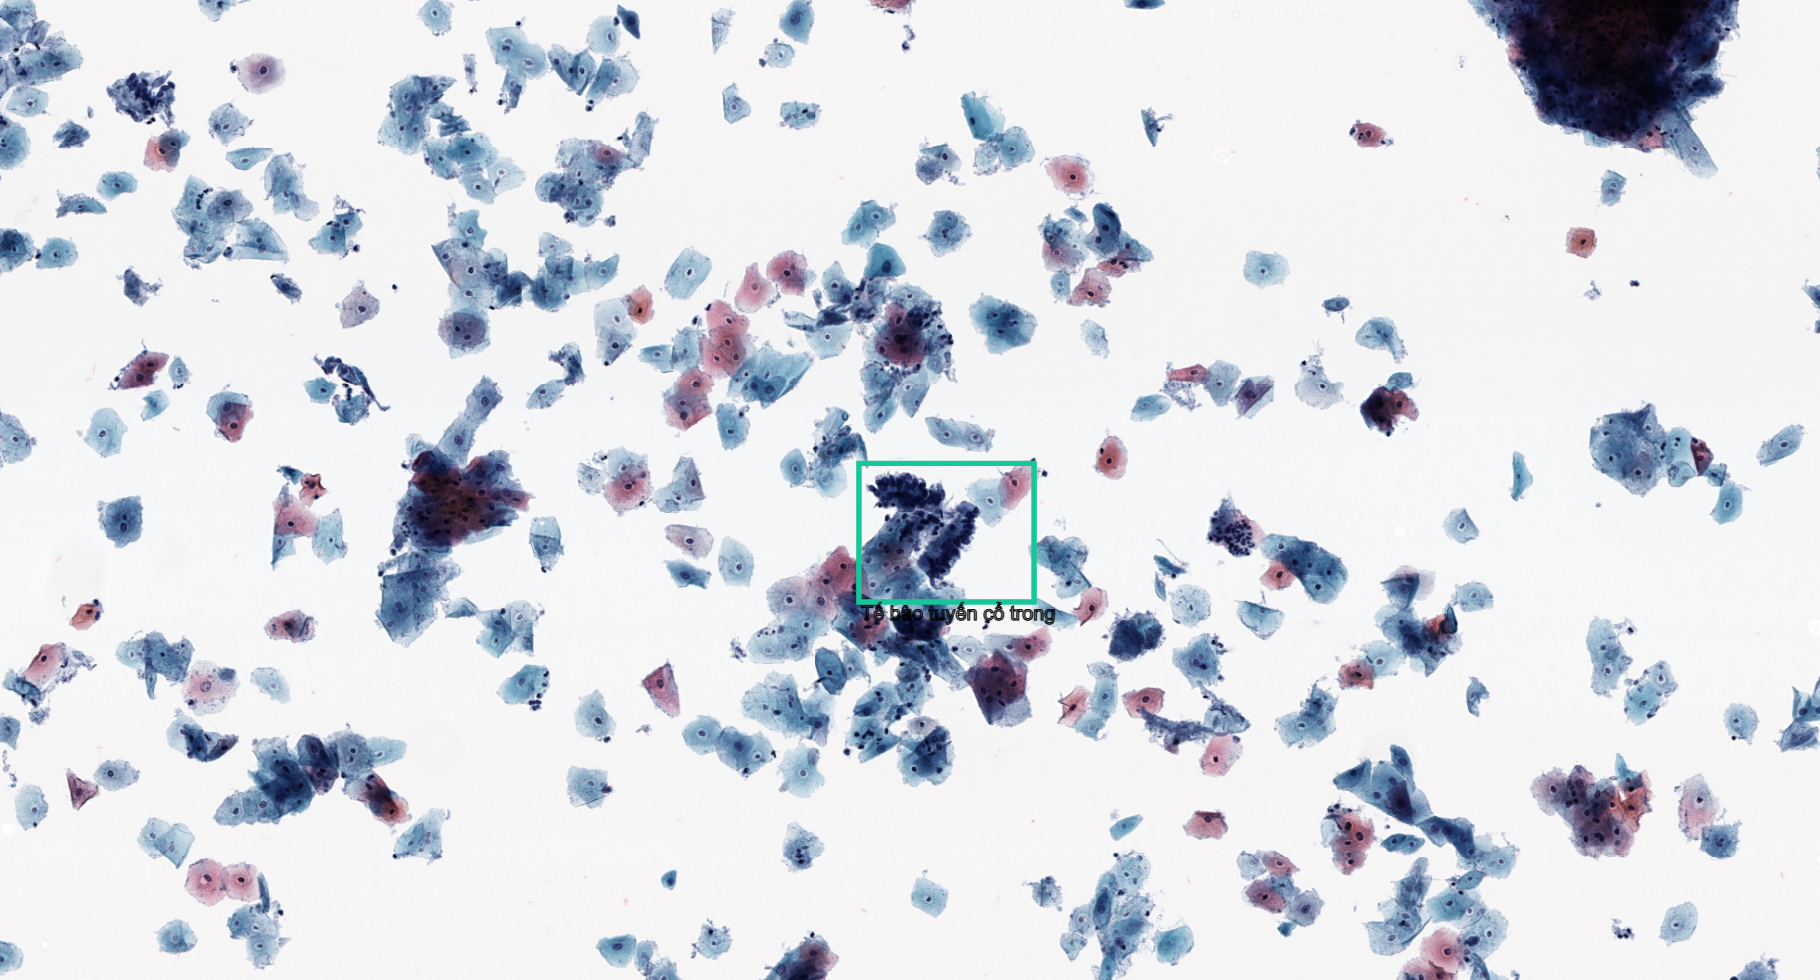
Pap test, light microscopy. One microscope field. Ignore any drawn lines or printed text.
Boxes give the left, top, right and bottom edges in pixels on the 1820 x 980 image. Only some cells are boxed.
1. Squamous cell(s) with a perinuclear halo: left=625, top=219, right=756, bottom=319
2. Squamous cell(s) with a perinuclear halo: left=728, top=721, right=873, bottom=831
3. Endocervical cell(s): left=859, top=463, right=1034, bottom=602
4. Squamous cell(s) with a perinuclear halo: left=1399, top=465, right=1520, bottom=585